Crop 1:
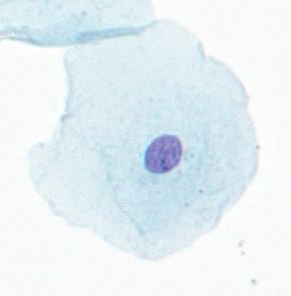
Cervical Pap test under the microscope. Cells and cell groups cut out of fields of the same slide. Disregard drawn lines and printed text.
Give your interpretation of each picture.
Seen here: intermediate squamous cell(s) (category: normal cellular component).
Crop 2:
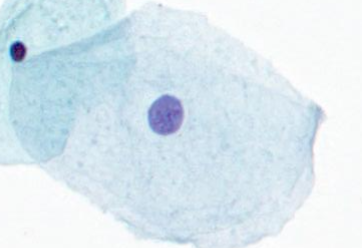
Interpretation: intermediate squamous cell(s).
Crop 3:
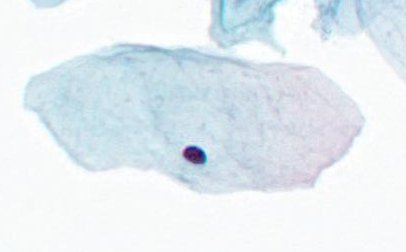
The finding here is superficial squamous cell(s).
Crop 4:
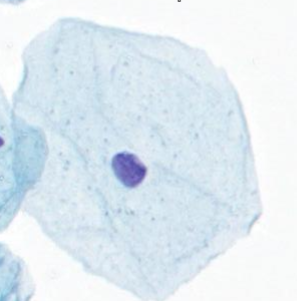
Intermediate squamous cell(s).
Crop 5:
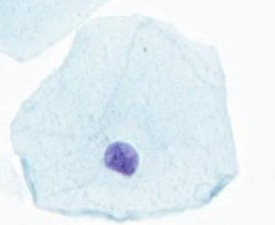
The finding here is intermediate squamous cell(s).
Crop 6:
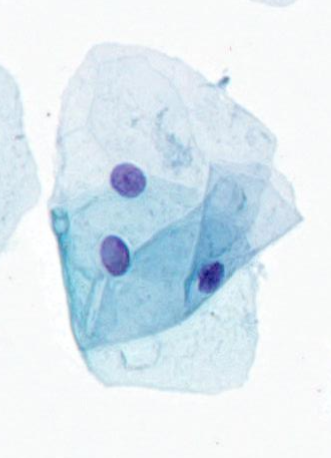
Interpretation: intermediate squamous cell(s).
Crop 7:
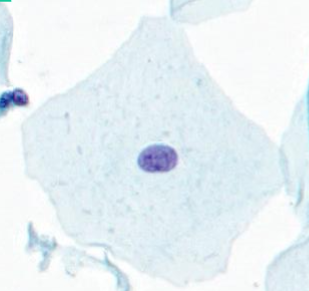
Read as intermediate squamous cell(s).
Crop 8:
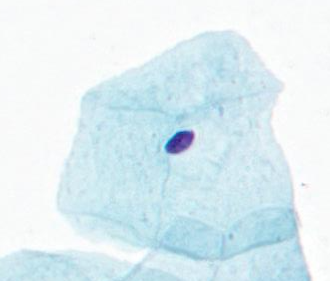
Seen here: superficial squamous cell(s) (category: normal cellular component).